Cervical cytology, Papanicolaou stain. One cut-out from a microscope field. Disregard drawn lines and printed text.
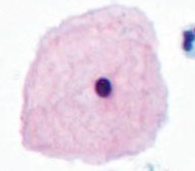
{"finding": "superficial squamous cell(s)", "category": "normal cellular component"}